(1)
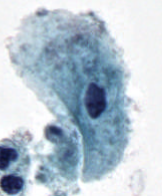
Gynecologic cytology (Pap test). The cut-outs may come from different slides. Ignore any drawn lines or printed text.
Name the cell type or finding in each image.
Seen here: intermediate squamous cell(s) (category: normal cellular component).
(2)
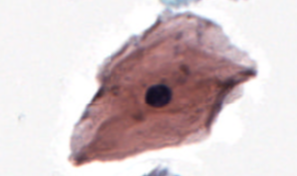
The finding here is superficial squamous cell(s).
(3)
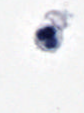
The finding here is neutrophil(s).
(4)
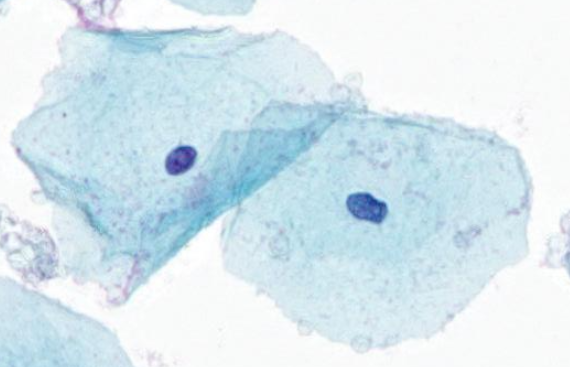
Seen here: intermediate squamous cell(s) (category: normal cellular component).
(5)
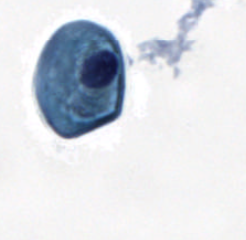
Read as parabasal cell(s).
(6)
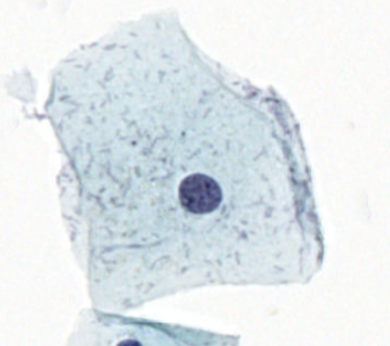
Seen here: intermediate squamous cell(s) (category: normal cellular component).